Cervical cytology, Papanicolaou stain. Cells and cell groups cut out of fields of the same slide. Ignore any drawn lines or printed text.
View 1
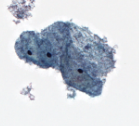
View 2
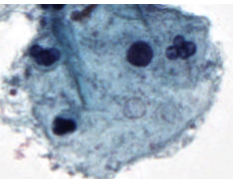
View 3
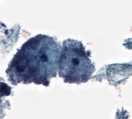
{"view_1": "Gardnerella vaginalis", "view_2": "superficial squamous cell(s)", "view_3": "Gardnerella vaginalis"}